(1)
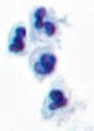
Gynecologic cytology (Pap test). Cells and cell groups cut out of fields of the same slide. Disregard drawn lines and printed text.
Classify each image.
This shows polymorphonuclear neutrophil(s).
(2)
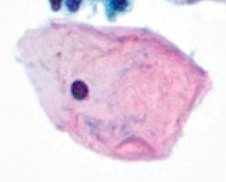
Read as superficial squamous cell(s).
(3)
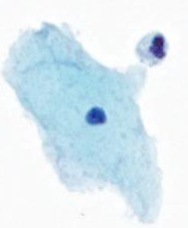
Seen here: intermediate squamous cell(s) (category: normal cellular component).